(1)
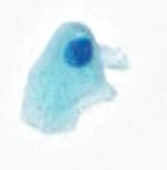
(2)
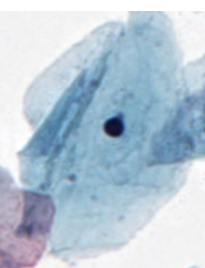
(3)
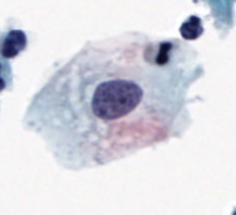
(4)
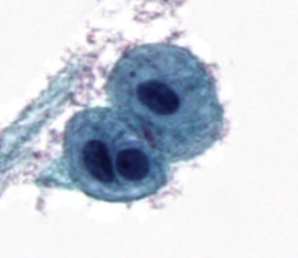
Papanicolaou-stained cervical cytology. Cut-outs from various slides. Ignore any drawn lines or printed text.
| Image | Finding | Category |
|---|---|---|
| 1 | squamous metaplasia | non-neoplastic finding |
| 2 | superficial squamous cell(s) | normal cellular component |
| 3 | intermediate squamous cell(s) | normal cellular component |
| 4 | ASC-US | epithelial cell abnormality, squamous |